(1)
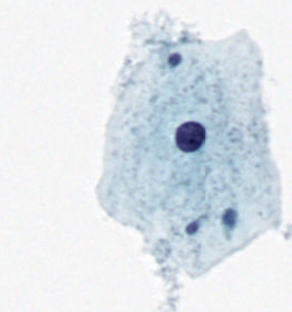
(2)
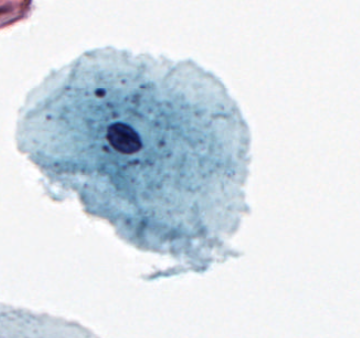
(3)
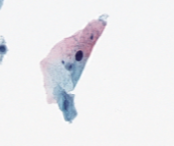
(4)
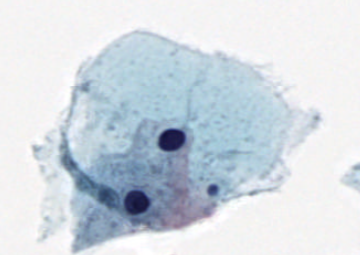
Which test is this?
Cervical Pap test under the microscope.
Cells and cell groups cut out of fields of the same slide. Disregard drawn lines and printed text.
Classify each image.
Image 1: intermediate squamous cell(s)
Image 2: intermediate squamous cell(s)
Image 3: Gardnerella vaginalis
Image 4: superficial squamous cell(s)